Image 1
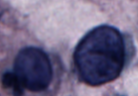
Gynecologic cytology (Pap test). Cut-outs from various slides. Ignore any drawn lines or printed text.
{"finding": "endometrial cells"}
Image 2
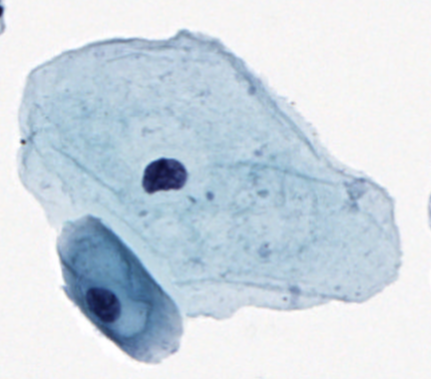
{"finding": "intermediate squamous cell(s)", "category": "normal cellular component"}
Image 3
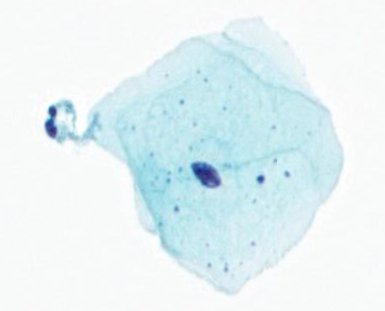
{"finding": "intermediate squamous cell(s)", "category": "normal cellular component"}
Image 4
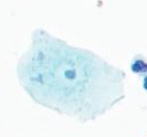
{"finding": "superficial squamous cell(s)", "category": "normal cellular component"}
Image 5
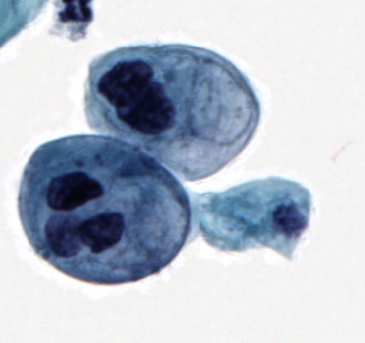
{"finding": "HSIL", "category": "epithelial cell abnormality, squamous"}